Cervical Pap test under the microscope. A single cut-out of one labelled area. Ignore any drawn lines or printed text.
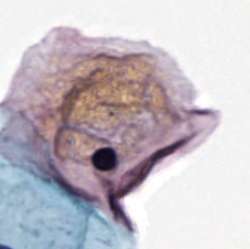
Interpretation: superficial squamous cell(s).